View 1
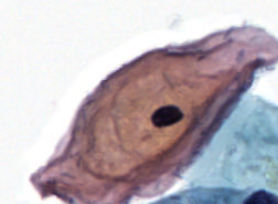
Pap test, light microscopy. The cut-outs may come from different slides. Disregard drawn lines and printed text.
Seen here: superficial squamous cell(s) (category: normal cellular component).
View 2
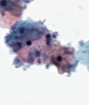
This shows Gardnerella vaginalis (shift in flora suggestive of bacterial vaginosis).
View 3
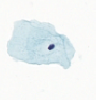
Superficial squamous cell(s). Category: normal cellular component.